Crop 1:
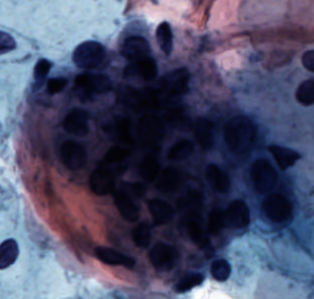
Papanicolaou-stained cervical cytology.
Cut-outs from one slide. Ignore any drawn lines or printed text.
{"finding": "endocervical cell(s)", "category": "normal cellular component"}
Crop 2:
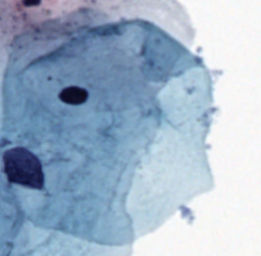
{"finding": "superficial squamous cell(s)", "category": "normal cellular component"}